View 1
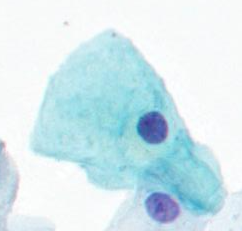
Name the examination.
Papanicolaou-stained cervical cytology.
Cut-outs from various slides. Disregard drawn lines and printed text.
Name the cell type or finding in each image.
The finding here is intermediate squamous cell(s).
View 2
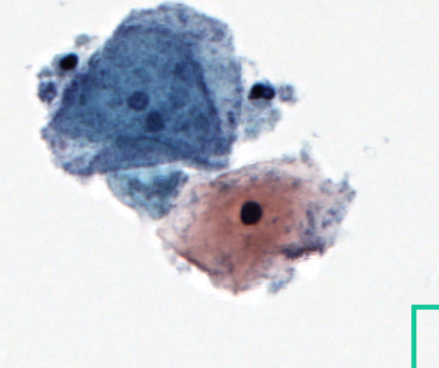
Seen here: Gardnerella vaginalis (category: organism).
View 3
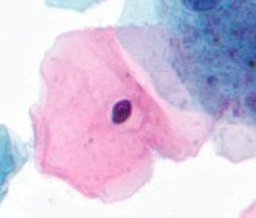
Read as superficial squamous cell(s).
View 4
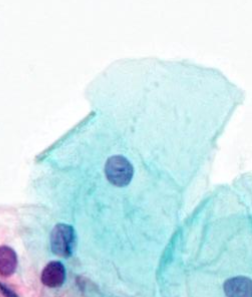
Intermediate squamous cell(s).
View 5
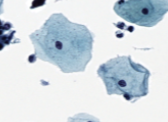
Intermediate squamous cell(s).
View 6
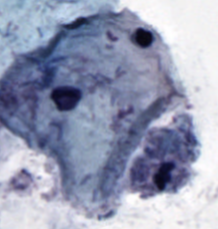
The finding here is intermediate squamous cell(s).